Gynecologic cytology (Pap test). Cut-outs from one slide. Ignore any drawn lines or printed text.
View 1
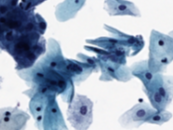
Seen here: Candida spp. (category: organism).
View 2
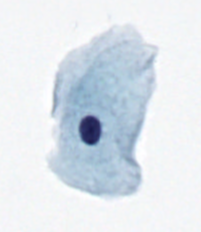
Seen here: superficial squamous cell(s) (category: normal cellular component).
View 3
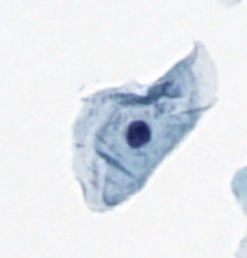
The finding here is superficial squamous cell(s).
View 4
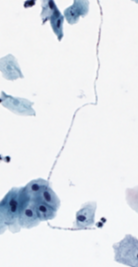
Seen here: Candida spp. (category: organism).
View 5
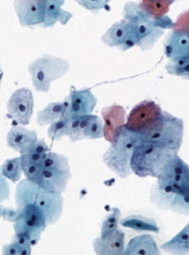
The finding here is Candida spp.